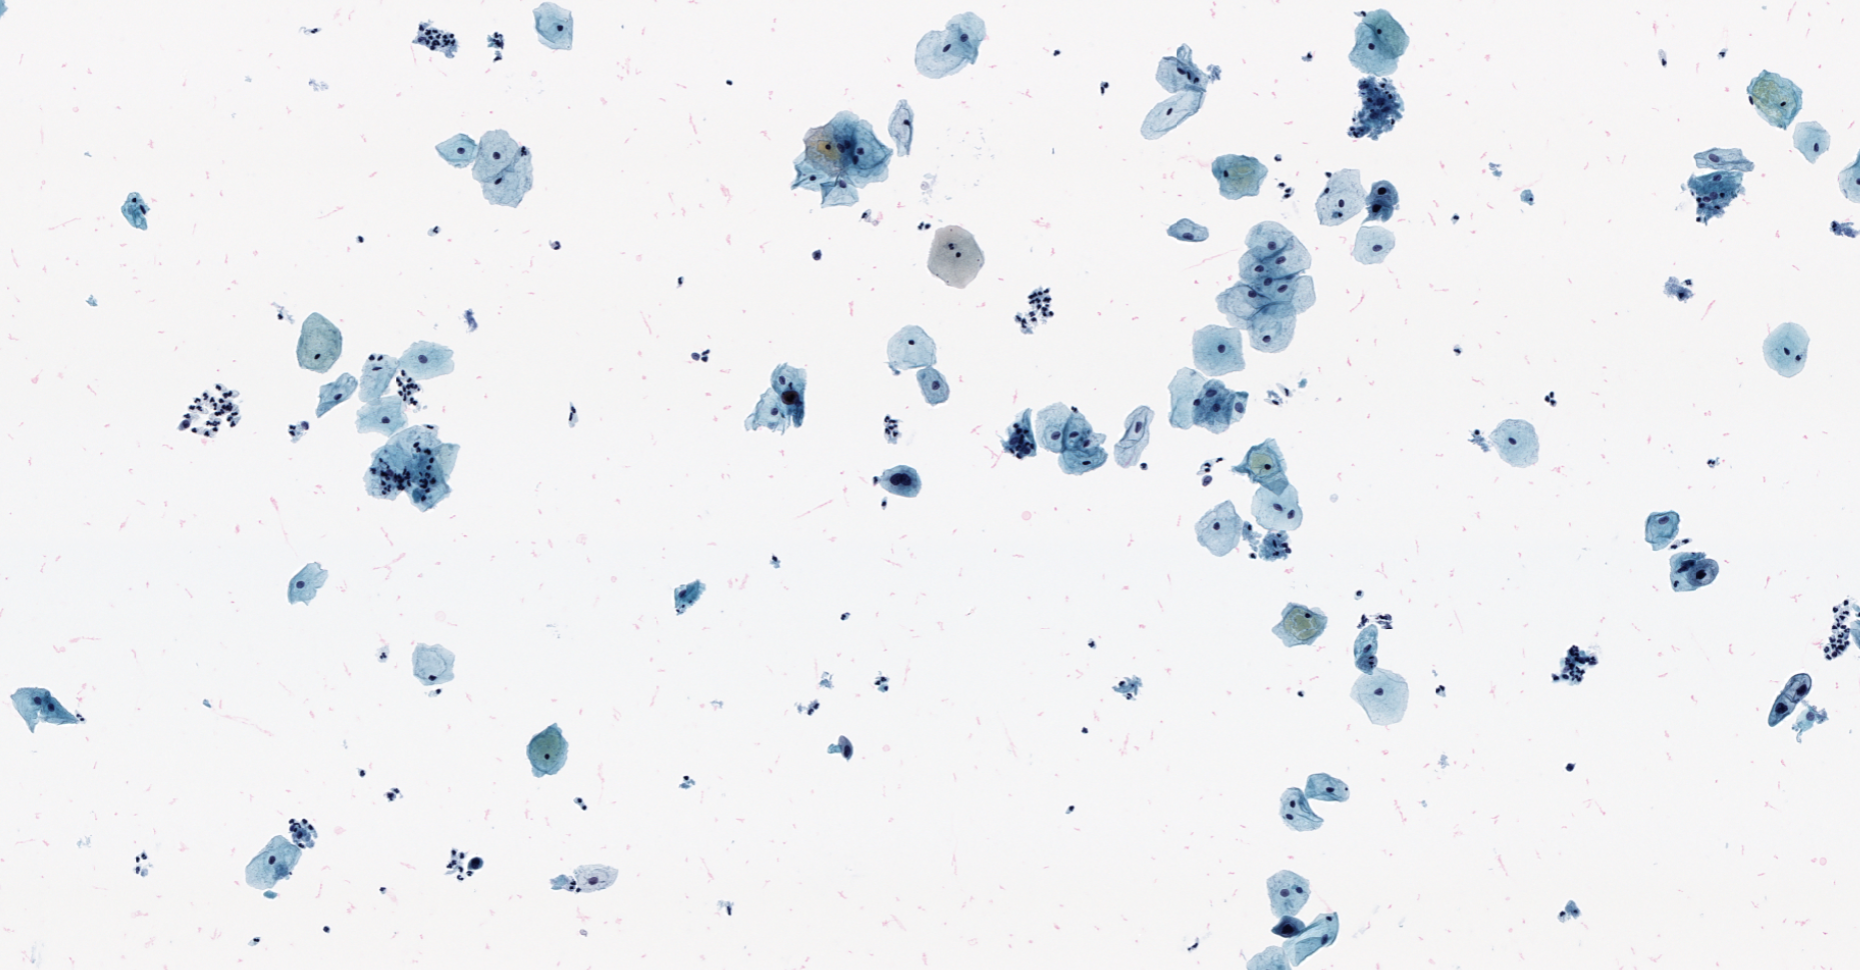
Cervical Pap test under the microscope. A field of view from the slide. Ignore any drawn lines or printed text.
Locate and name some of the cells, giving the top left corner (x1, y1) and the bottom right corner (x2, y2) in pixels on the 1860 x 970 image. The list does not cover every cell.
- x1=868, y1=438, x2=935, y2=515: ASC-H